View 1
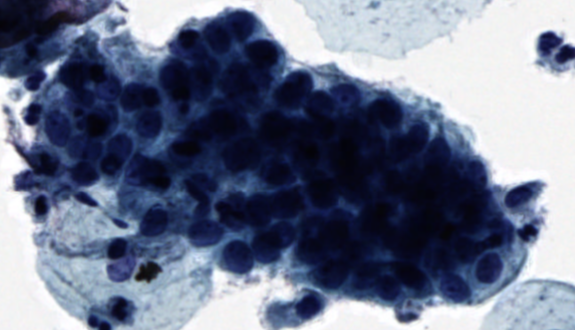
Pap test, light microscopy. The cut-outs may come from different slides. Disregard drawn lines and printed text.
{"finding": "basal cell(s)", "category": "normal cellular component"}
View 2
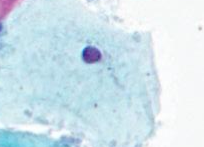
{"finding": "superficial squamous cell(s)", "category": "normal cellular component"}
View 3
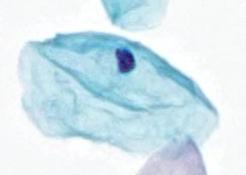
{"finding": "superficial squamous cell(s)", "category": "normal cellular component"}
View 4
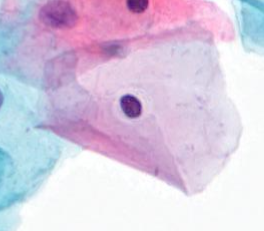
{"finding": "superficial squamous cell(s)", "category": "normal cellular component"}
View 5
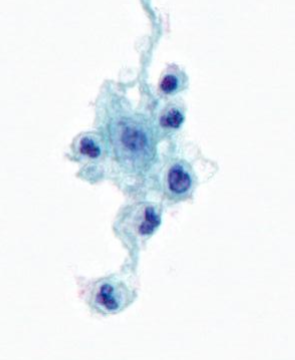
{"finding": "neutrophil(s)"}